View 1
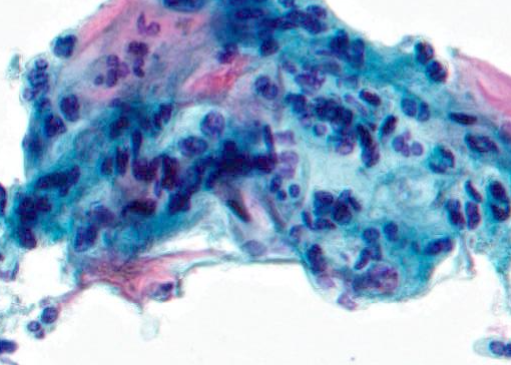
Papanicolaou-stained cervical cytology.
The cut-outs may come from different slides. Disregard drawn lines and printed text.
Finding: polymorphonuclear neutrophil(s)
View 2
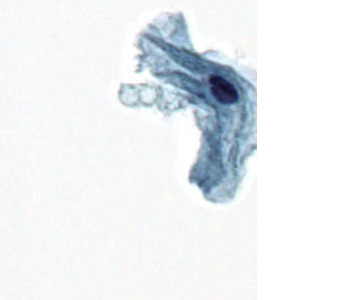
Finding: intermediate squamous cell(s)
Category: normal cellular component
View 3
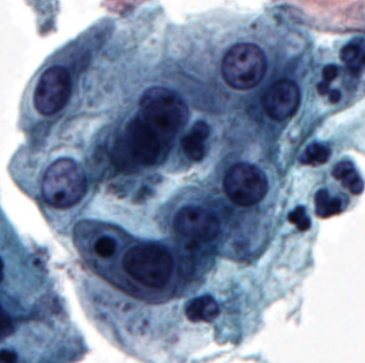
Finding: ASC-US
Category: epithelial cell abnormality, squamous
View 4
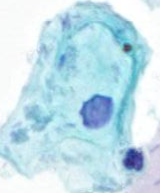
Finding: intermediate squamous cell(s)
Category: normal cellular component
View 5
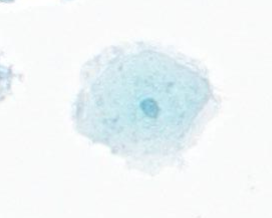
Finding: intermediate squamous cell(s)
Category: normal cellular component